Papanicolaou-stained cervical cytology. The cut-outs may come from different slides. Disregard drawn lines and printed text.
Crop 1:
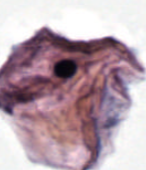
Finding: superficial squamous cell(s)
Category: normal cellular component
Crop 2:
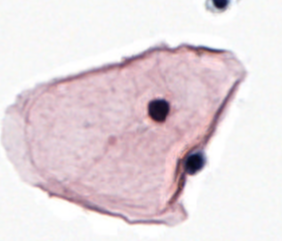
Finding: superficial squamous cell(s)
Category: normal cellular component
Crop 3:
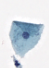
Finding: intermediate squamous cell(s)
Category: normal cellular component
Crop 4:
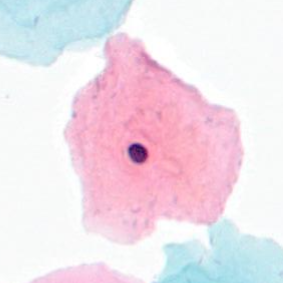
Finding: superficial squamous cell(s)
Category: normal cellular component
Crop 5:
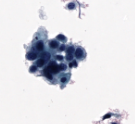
Finding: squamous cell carcinoma (SCC)
Category: epithelial cell abnormality, squamous
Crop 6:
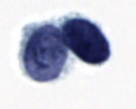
Finding: atypical squamous cells, cannot exclude HSIL (ASC-H)
Category: epithelial cell abnormality, squamous
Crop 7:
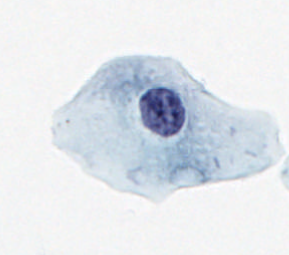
Finding: squamous cell(s) with a perinuclear halo
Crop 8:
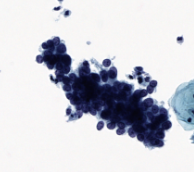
Finding: atypical squamous cells, cannot exclude HSIL (ASC-H)
Category: epithelial cell abnormality, squamous